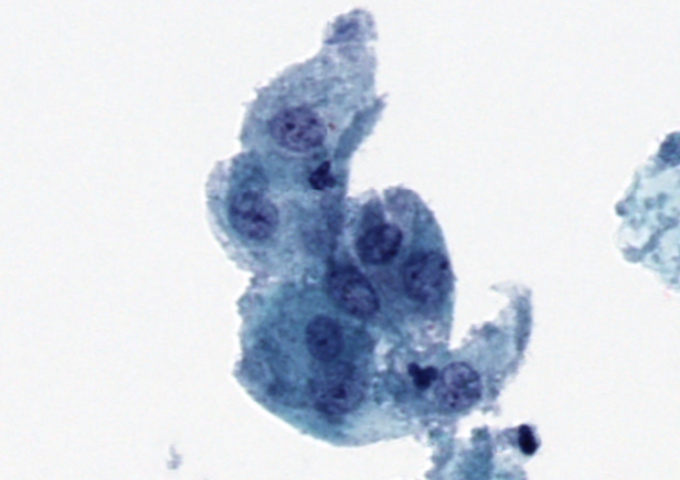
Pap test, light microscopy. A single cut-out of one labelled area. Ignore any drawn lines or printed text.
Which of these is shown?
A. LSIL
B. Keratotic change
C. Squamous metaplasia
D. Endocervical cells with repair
C. Squamous metaplasia